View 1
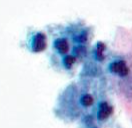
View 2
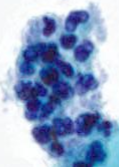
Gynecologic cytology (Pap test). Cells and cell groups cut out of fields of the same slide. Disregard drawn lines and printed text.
View 1: polymorphonuclear neutrophil(s)
View 2: polymorphonuclear neutrophil(s)